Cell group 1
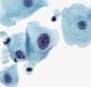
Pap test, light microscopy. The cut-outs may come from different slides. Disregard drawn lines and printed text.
Seen here: low-grade squamous intraepithelial lesion (LSIL) (category: epithelial cell abnormality, squamous).
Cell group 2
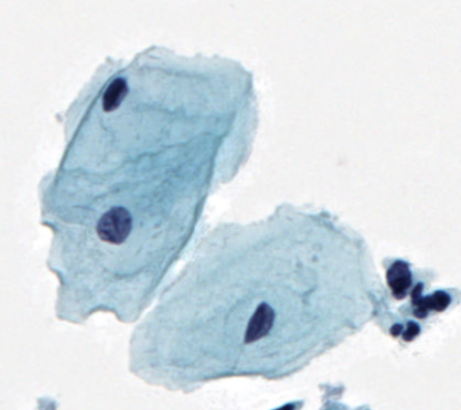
Interpretation: intermediate squamous cell(s).
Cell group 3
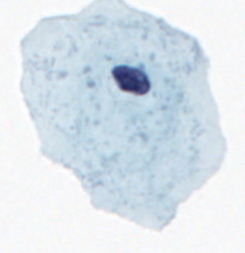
The finding here is intermediate squamous cell(s).
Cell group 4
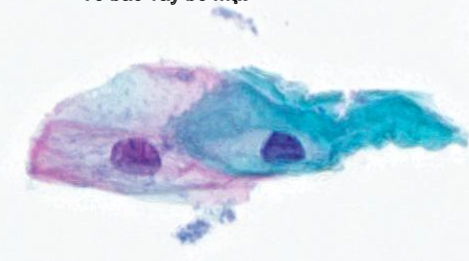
Read as ASC-US.
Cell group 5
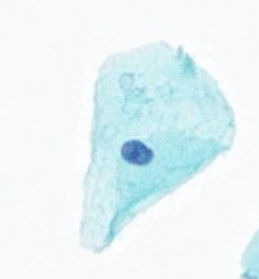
Intermediate squamous cell(s).